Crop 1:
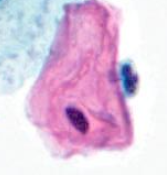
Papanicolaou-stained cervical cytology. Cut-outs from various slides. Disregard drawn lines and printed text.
Superficial squamous cell(s).
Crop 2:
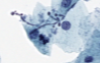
Fungal organisms morphologically consistent with Candida spp. Category: organism.
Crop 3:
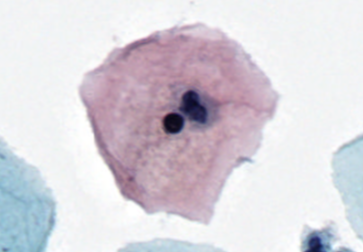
Interpretation: superficial squamous cell(s).
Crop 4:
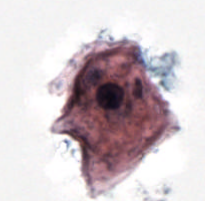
Seen here: intermediate squamous cell(s) (category: normal cellular component).
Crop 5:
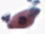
Read as atypical squamous cells of undetermined significance (ASC-US).
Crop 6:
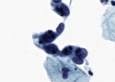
The finding here is high-grade squamous intraepithelial lesion (HSIL).